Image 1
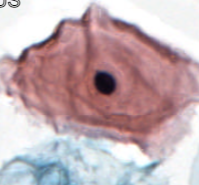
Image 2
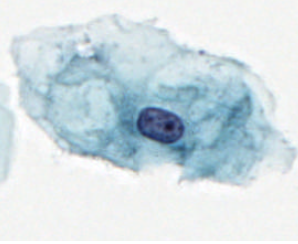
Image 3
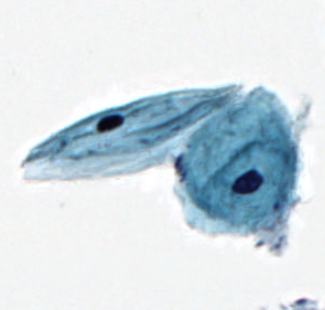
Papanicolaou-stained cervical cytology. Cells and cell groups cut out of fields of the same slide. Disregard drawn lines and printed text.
Image 1: superficial squamous cell(s)
Image 2: intermediate squamous cell(s)
Image 3: superficial squamous cell(s)